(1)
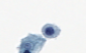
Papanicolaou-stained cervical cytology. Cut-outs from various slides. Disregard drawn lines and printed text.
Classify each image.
This shows squamous metaplasia.
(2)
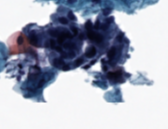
Interpretation: endocervical glandular cell(s).
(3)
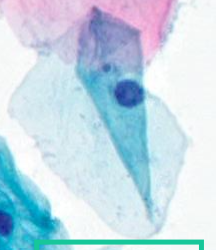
The finding here is intermediate squamous cell(s).
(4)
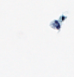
Interpretation: neutrophil(s).
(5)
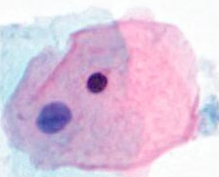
Superficial squamous cell(s).
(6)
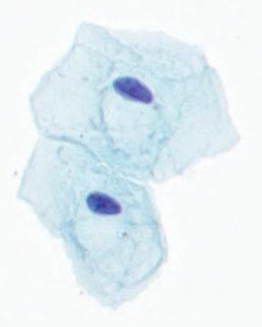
Interpretation: intermediate squamous cell(s).
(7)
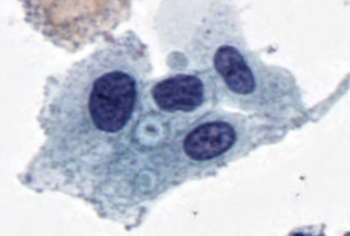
This shows ASC-H.
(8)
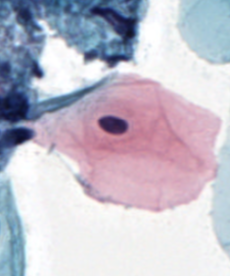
Superficial squamous cell(s).